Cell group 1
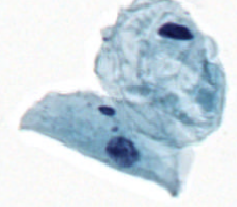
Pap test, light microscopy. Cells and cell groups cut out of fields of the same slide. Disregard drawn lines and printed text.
Intermediate squamous cell(s).
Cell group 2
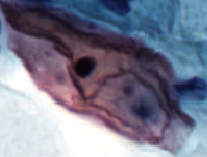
Read as LSIL.
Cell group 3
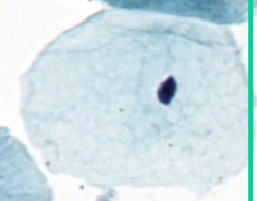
Superficial squamous cell(s).
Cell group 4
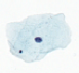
Superficial squamous cell(s). Category: normal cellular component.
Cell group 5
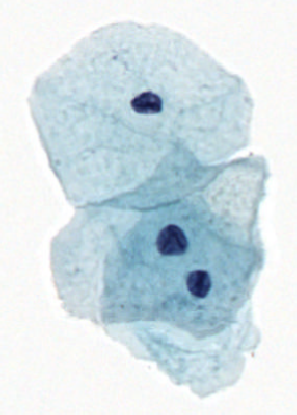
Intermediate squamous cell(s).